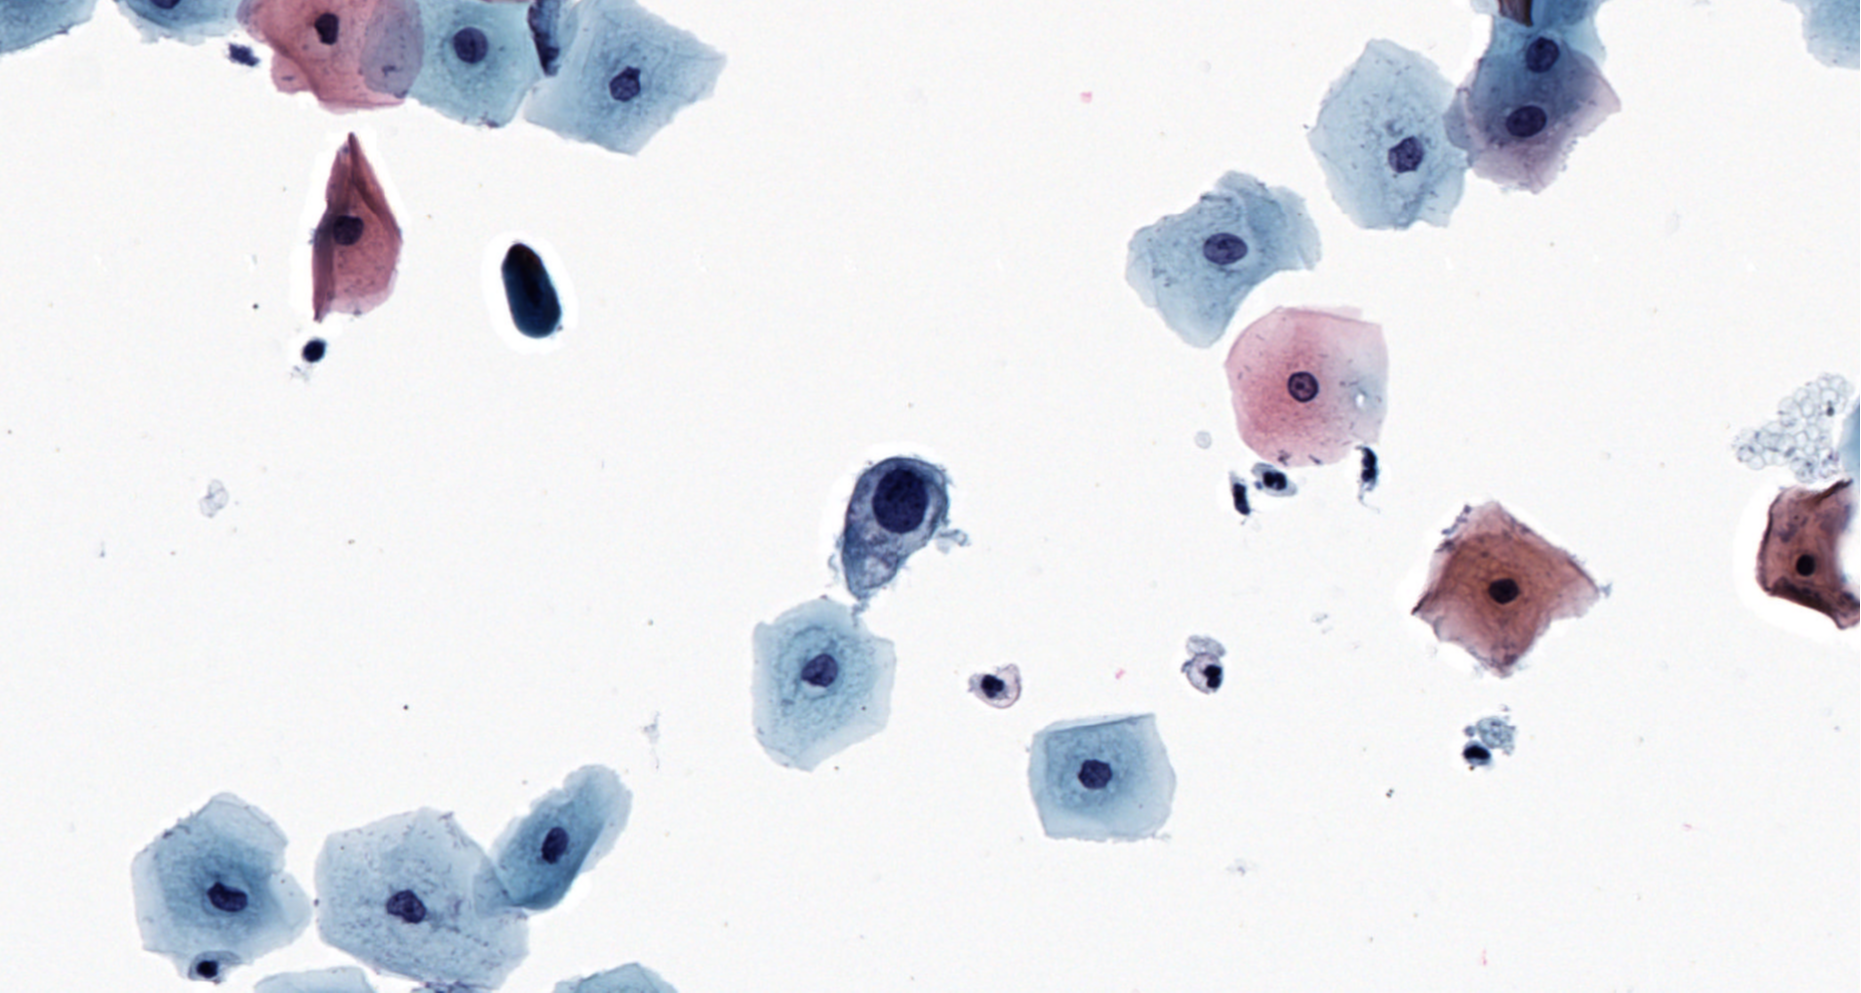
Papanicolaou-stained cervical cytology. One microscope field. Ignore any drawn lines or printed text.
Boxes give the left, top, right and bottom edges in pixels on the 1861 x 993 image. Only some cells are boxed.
HSIL at left=757, top=422, right=975, bottom=614
HSIL at left=813, top=440, right=988, bottom=642
Superficial squamous cell(s) at left=1395, top=468, right=1618, bottom=701